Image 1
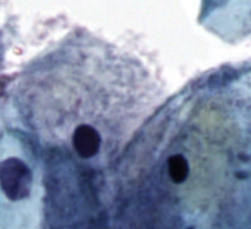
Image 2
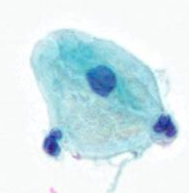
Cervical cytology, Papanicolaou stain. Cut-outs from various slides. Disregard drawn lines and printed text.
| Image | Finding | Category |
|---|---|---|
| 1 | Gardnerella vaginalis (shift in flora suggestive of bacterial vaginosis) | organism |
| 2 | intermediate squamous cell(s) | normal cellular component |